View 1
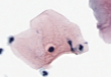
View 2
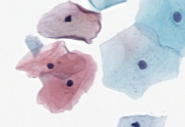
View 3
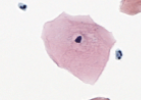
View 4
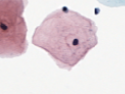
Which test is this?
Gynecologic cytology (Pap test).
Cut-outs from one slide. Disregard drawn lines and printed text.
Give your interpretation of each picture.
View 1: superficial squamous cell(s)
View 2: superficial squamous cell(s)
View 3: superficial squamous cell(s)
View 4: superficial squamous cell(s)